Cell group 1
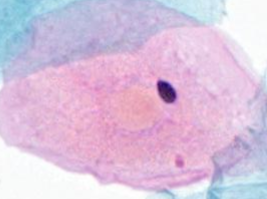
Cervical Pap test under the microscope.
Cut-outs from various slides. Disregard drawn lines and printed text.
Interpretation: superficial squamous cell(s).
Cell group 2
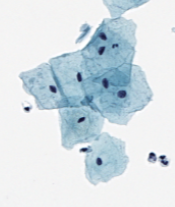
This shows intermediate squamous cell(s).
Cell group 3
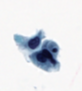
The finding here is atypical squamous cells, cannot exclude HSIL (ASC-H).
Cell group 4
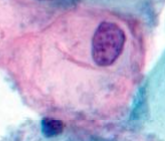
Read as LSIL.